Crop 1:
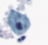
Cervical Pap test under the microscope.
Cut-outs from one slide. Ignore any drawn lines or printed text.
The finding here is intermediate squamous cell(s).
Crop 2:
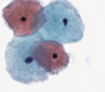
Interpretation: superficial squamous cell(s).